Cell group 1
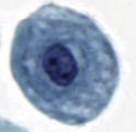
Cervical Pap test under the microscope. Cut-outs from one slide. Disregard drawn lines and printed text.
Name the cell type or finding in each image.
This shows parabasal cell(s).
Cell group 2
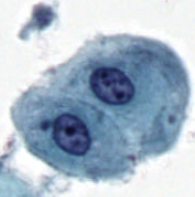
Parabasal cell(s). Category: normal cellular component.
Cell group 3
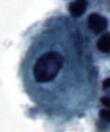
Read as parabasal cell(s).
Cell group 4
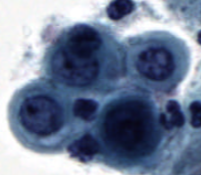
Seen here: endocervical glandular cell(s) (category: normal cellular component).